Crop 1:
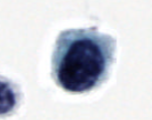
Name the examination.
Cervical Pap test under the microscope.
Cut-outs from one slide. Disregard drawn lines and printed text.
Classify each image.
The finding here is atypical squamous cells, cannot exclude HSIL (ASC-H).
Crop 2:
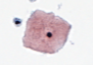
Interpretation: superficial squamous cell(s).
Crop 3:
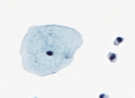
Seen here: superficial squamous cell(s) (category: normal cellular component).
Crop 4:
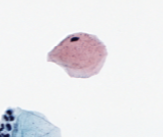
Interpretation: superficial squamous cell(s).
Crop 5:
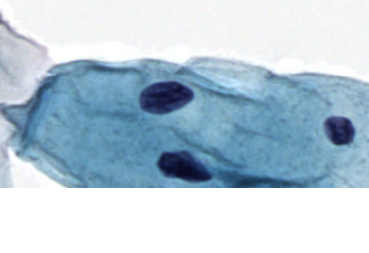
Interpretation: intermediate squamous cell(s).
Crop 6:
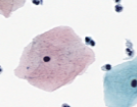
Interpretation: superficial squamous cell(s).
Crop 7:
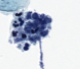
The finding here is neutrophil(s).
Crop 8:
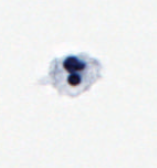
Read as neutrophil(s).